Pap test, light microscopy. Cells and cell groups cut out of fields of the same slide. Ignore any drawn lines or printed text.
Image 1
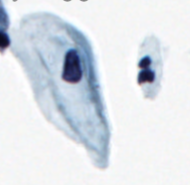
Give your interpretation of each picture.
This shows intermediate squamous cell(s).
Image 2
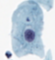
Read as atypical squamous cells of undetermined significance (ASC-US).
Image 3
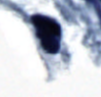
The finding here is ASC-H.
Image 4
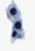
The finding here is LSIL.
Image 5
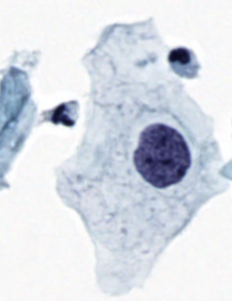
This shows LSIL.